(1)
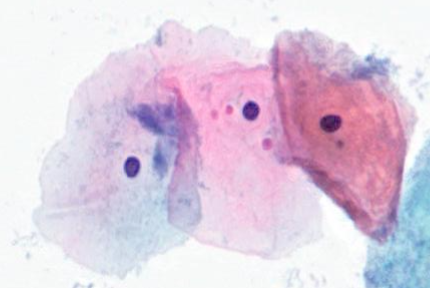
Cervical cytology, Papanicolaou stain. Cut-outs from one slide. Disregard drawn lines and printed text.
Seen here: superficial squamous cell(s) (category: normal cellular component).
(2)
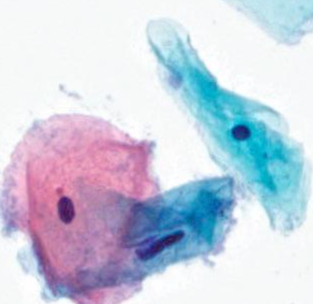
Seen here: superficial squamous cell(s) (category: normal cellular component).
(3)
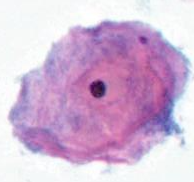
Interpretation: superficial squamous cell(s).
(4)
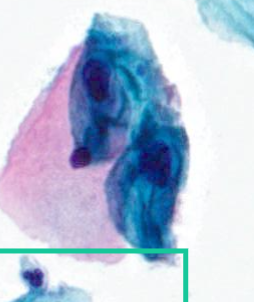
This shows atypical squamous cells of undetermined significance (ASC-US).
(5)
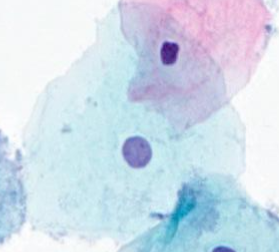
The finding here is superficial squamous cell(s).
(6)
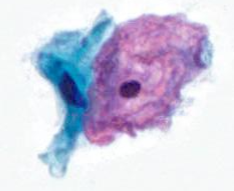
Superficial squamous cell(s). Category: normal cellular component.
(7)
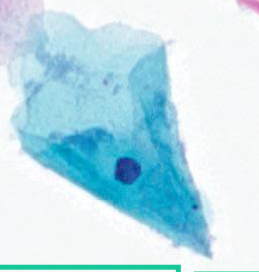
Superficial squamous cell(s).
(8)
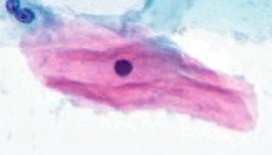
Read as superficial squamous cell(s).